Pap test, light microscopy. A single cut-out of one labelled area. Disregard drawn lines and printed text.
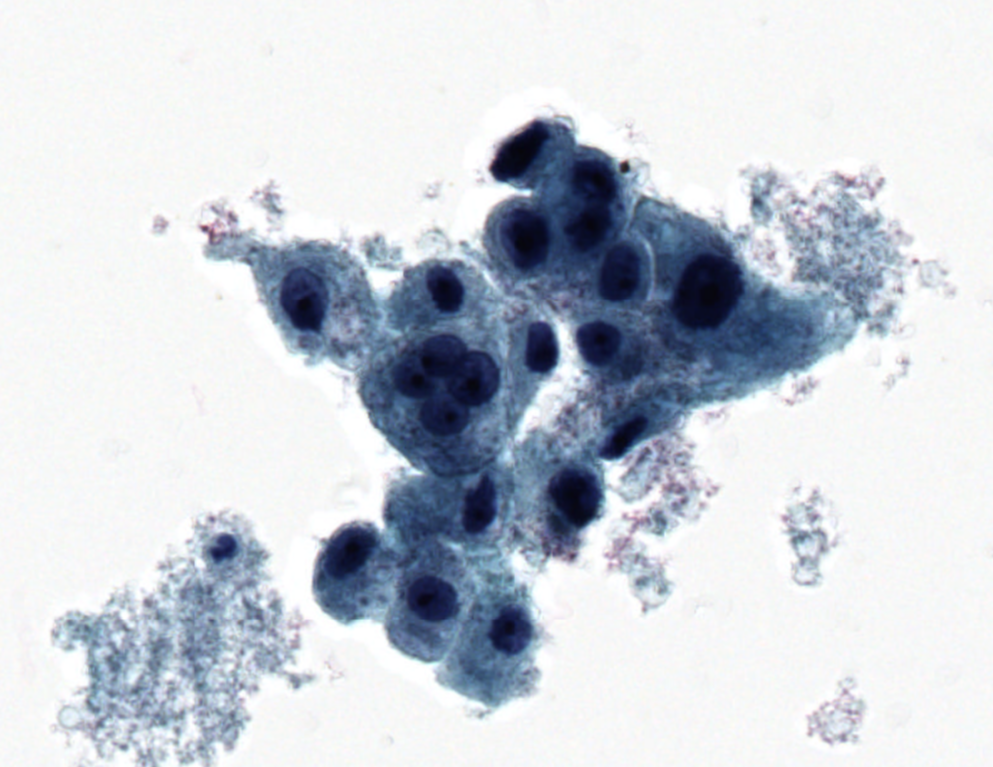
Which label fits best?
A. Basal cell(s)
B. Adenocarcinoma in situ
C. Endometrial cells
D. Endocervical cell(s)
D. Endocervical cell(s)